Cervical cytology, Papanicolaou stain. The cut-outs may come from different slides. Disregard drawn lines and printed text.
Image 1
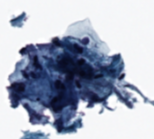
Gardnerella vaginalis.
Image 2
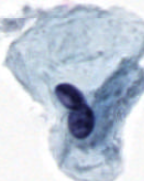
Read as intermediate squamous cell(s).
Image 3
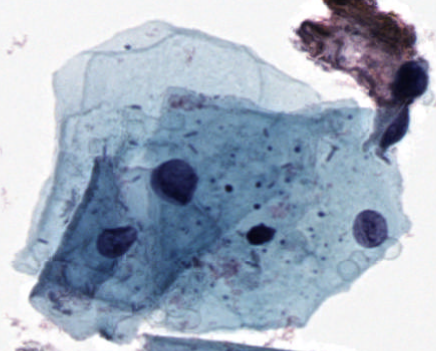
Intermediate squamous cell(s).
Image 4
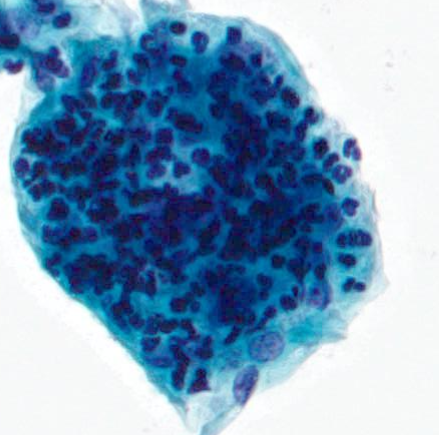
This shows neutrophil(s).